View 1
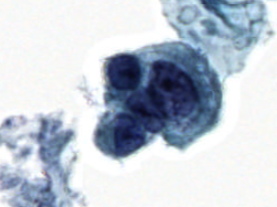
Cervical Pap test under the microscope.
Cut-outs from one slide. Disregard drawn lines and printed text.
This shows atypical glandular cells, favor neoplastic (AGC-FN).
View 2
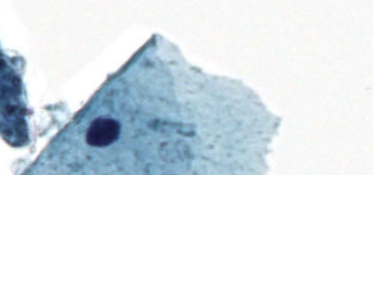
Read as intermediate squamous cell(s).
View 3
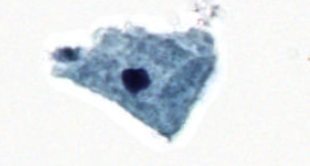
Interpretation: intermediate squamous cell(s).